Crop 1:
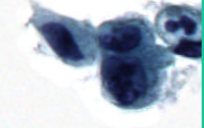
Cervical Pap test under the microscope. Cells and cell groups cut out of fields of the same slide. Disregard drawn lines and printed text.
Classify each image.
Read as atypical glandular cells, favor neoplastic (AGC-FN).
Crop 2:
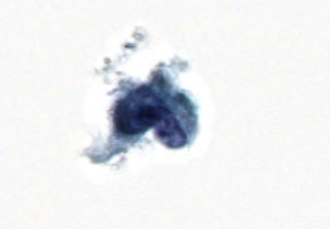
Atypical glandular cells, NOS. Category: epithelial cell abnormality, glandular.
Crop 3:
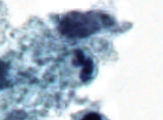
Interpretation: neutrophil(s).
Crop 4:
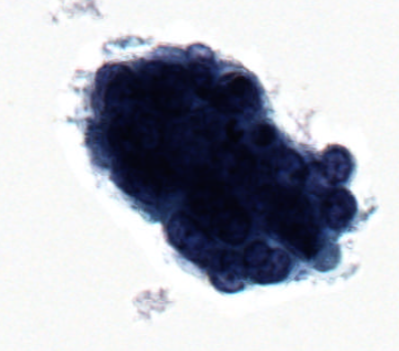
Interpretation: atypical glandular cells, favor neoplastic (AGC-FN).
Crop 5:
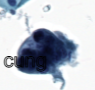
Atypical glandular cells, favor neoplastic (AGC-FN). Category: epithelial cell abnormality, glandular.
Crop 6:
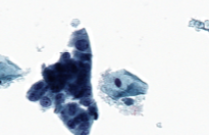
Atypical glandular cells, favor neoplastic (AGC-FN). Category: epithelial cell abnormality, glandular.